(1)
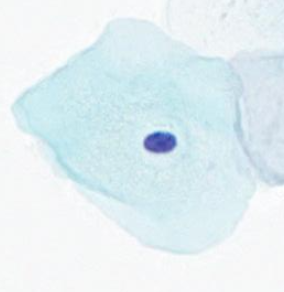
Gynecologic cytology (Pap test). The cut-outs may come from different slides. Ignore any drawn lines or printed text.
The finding here is superficial squamous cell(s).
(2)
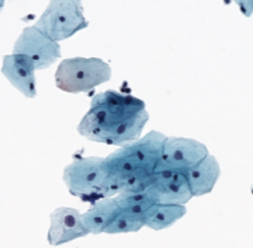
Intermediate squamous cell(s). Category: normal cellular component.
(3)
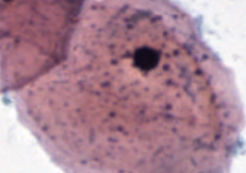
Superficial squamous cell(s).
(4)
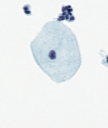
Seen here: intermediate squamous cell(s) (category: normal cellular component).